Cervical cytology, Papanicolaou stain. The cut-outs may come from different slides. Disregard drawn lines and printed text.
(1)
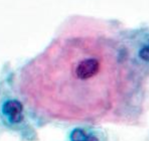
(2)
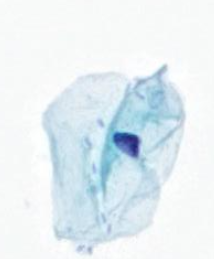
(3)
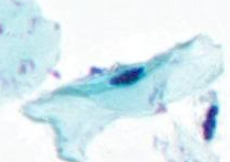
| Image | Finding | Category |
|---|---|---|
| 1 | superficial squamous cell(s) | normal cellular component |
| 2 | intermediate squamous cell(s) | normal cellular component |
| 3 | superficial squamous cell(s) | normal cellular component |